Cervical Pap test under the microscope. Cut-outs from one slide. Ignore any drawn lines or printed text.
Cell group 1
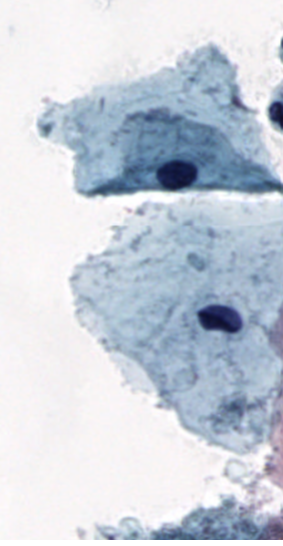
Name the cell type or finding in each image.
Seen here: superficial squamous cell(s) (category: normal cellular component).
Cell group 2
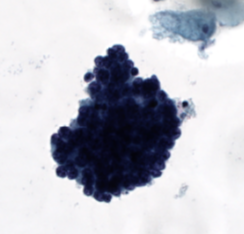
Interpretation: adenocarcinoma in situ (AIS).
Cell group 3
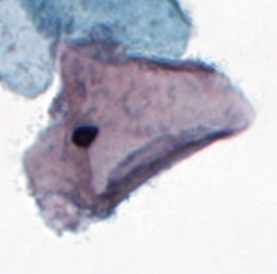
Read as superficial squamous cell(s).
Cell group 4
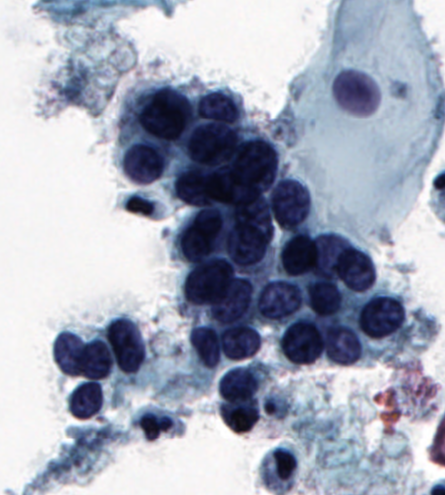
Read as adenocarcinoma in situ (AIS).
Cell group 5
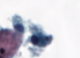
The finding here is squamous metaplasia.
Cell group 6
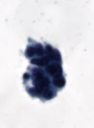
The finding here is endocervical glandular cell(s).